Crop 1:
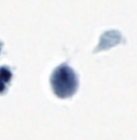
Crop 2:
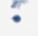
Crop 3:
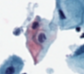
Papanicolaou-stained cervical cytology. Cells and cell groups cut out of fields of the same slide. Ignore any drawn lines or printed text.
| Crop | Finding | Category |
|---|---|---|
| 1 | Trichomonas vaginalis | organism |
| 2 | Trichomonas vaginalis | organism |
| 3 | squamous cell(s) with repair | non-neoplastic finding |